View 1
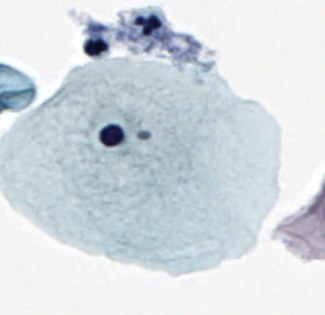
Pap test, light microscopy.
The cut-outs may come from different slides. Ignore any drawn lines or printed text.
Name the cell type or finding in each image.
The finding here is superficial squamous cell(s).
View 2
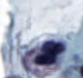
This shows neutrophil(s).
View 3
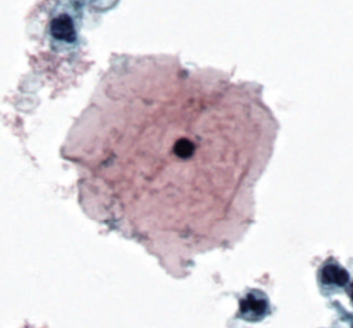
Seen here: superficial squamous cell(s) (category: normal cellular component).
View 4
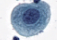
Seen here: parabasal cell(s) (category: normal cellular component).
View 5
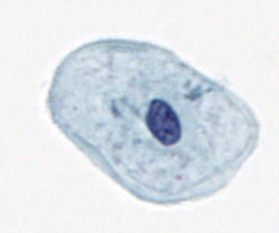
Interpretation: intermediate squamous cell(s).
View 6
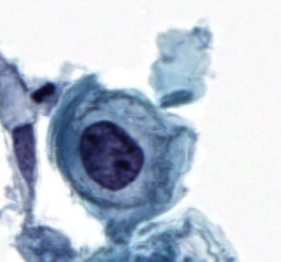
The finding here is LSIL.
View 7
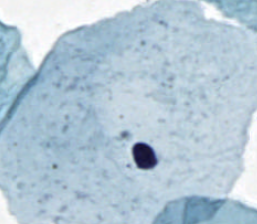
Superficial squamous cell(s).
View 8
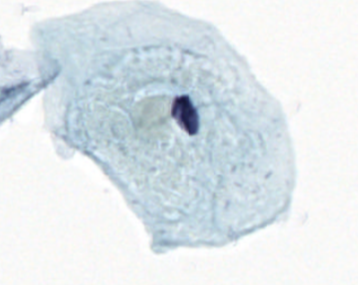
Read as superficial squamous cell(s).